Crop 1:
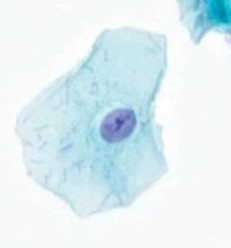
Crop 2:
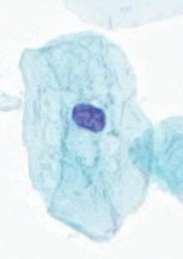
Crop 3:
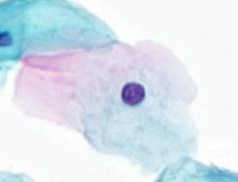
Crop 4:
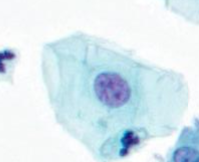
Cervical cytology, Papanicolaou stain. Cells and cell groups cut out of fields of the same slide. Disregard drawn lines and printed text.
Crop 1: intermediate squamous cell(s)
Crop 2: intermediate squamous cell(s)
Crop 3: superficial squamous cell(s)
Crop 4: intermediate squamous cell(s)